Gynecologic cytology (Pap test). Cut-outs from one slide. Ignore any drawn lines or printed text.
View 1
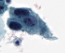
The finding here is low-grade squamous intraepithelial lesion (LSIL).
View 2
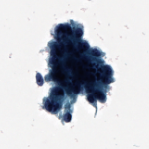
Read as high-grade squamous intraepithelial lesion (HSIL).
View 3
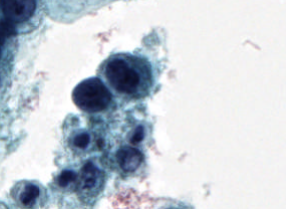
This shows high-grade squamous intraepithelial lesion (HSIL).
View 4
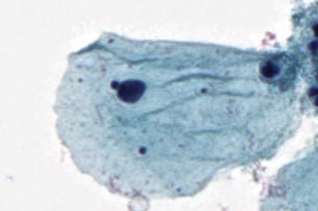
Superficial squamous cell(s).
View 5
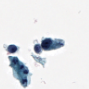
ASC-H. Category: epithelial cell abnormality, squamous.